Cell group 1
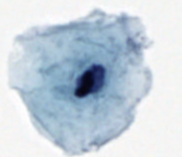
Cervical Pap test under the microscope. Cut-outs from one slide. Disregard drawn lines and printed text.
Finding: intermediate squamous cell(s)
Category: normal cellular component
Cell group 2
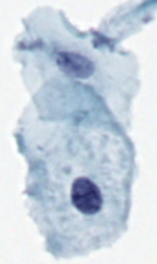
Finding: intermediate squamous cell(s)
Category: normal cellular component